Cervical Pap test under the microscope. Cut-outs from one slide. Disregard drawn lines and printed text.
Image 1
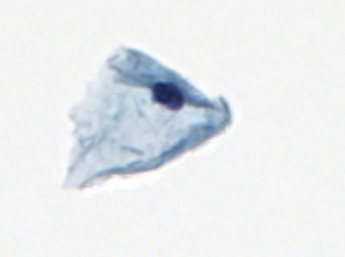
The finding here is intermediate squamous cell(s).
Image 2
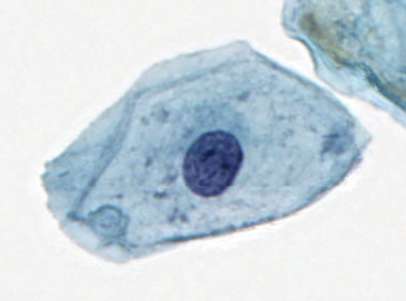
ASC-US. Category: epithelial cell abnormality, squamous.
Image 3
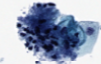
This shows polymorphonuclear neutrophil(s).
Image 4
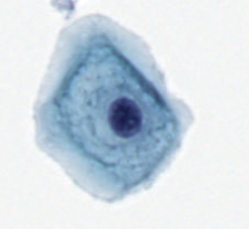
Interpretation: intermediate squamous cell(s).